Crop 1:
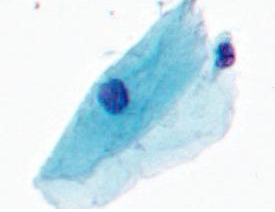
Cervical cytology, Papanicolaou stain.
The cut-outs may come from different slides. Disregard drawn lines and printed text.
Finding: intermediate squamous cell(s)
Category: normal cellular component
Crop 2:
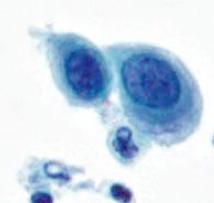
Finding: atypical squamous cells, cannot exclude HSIL (ASC-H)
Category: epithelial cell abnormality, squamous
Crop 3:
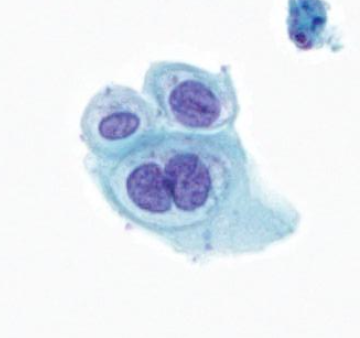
Finding: atypical squamous cells, cannot exclude HSIL (ASC-H)
Category: epithelial cell abnormality, squamous
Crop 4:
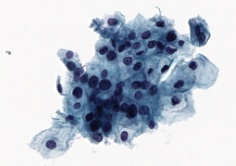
Finding: low-grade squamous intraepithelial lesion (LSIL)
Category: epithelial cell abnormality, squamous